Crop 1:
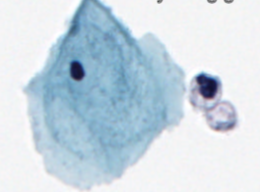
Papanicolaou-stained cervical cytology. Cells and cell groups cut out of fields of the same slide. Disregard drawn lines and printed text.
Seen here: superficial squamous cell(s) (category: normal cellular component).
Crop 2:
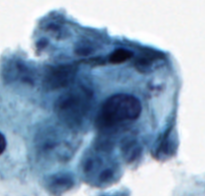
Trichomonas vaginalis.
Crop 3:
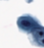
Interpretation: squamous metaplasia.